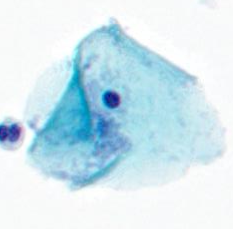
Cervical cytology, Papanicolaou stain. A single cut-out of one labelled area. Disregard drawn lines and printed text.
Finding: intermediate squamous cell(s)
Category: normal cellular component